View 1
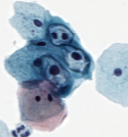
Cervical Pap test under the microscope.
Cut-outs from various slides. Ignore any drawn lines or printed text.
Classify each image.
LSIL. Category: epithelial cell abnormality, squamous.
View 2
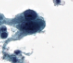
This shows ASC-H.
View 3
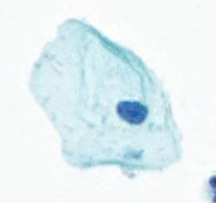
Intermediate squamous cell(s).
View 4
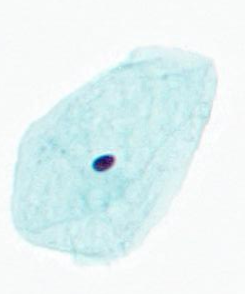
Superficial squamous cell(s). Category: normal cellular component.
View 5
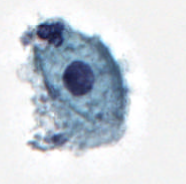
Intermediate squamous cell(s). Category: normal cellular component.